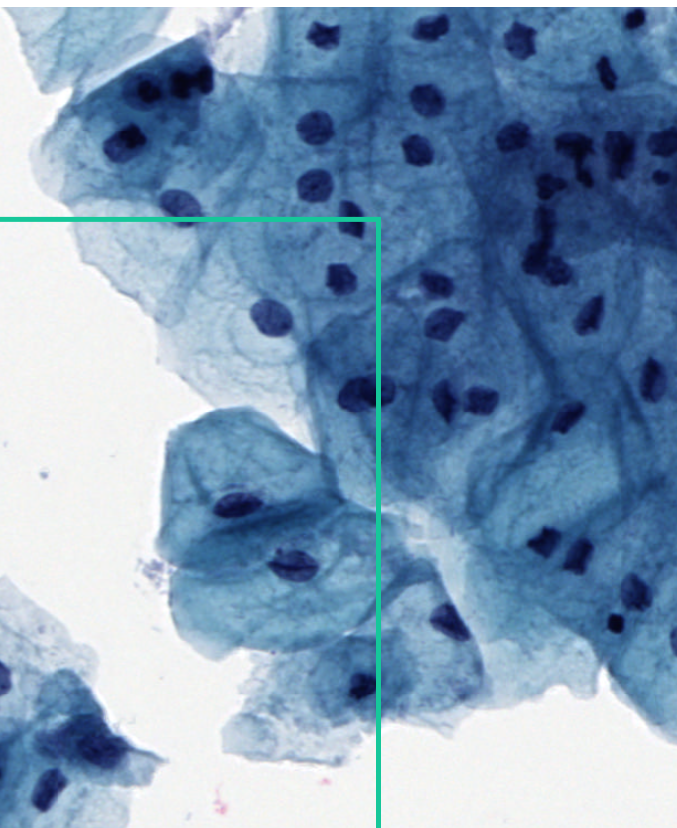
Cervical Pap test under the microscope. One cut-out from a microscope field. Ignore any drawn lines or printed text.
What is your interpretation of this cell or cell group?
Intermediate squamous cell(s). Category: normal cellular component.